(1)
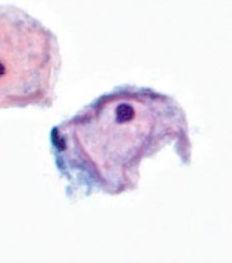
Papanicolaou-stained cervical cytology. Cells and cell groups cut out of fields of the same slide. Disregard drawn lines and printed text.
Superficial squamous cell(s). Category: normal cellular component.
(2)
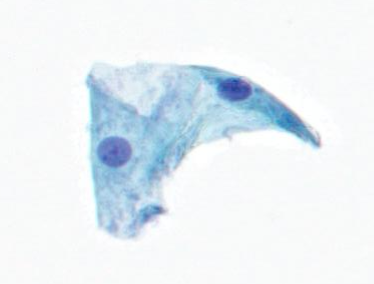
Interpretation: intermediate squamous cell(s).
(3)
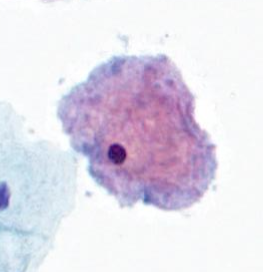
Superficial squamous cell(s). Category: normal cellular component.
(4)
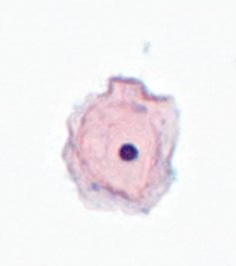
Seen here: superficial squamous cell(s) (category: normal cellular component).
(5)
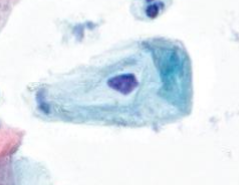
Read as intermediate squamous cell(s).